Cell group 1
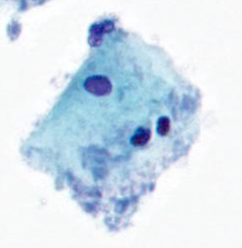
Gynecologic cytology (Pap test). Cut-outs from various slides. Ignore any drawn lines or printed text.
Intermediate squamous cell(s). Category: normal cellular component.
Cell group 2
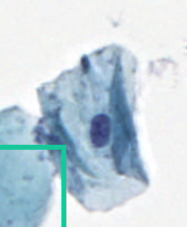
The finding here is superficial squamous cell(s).
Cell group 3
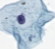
Seen here: intermediate squamous cell(s) (category: normal cellular component).
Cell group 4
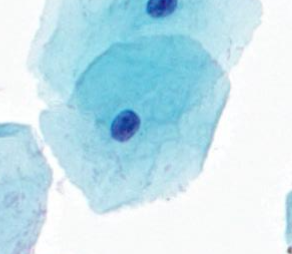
This shows intermediate squamous cell(s).
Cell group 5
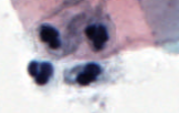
The finding here is neutrophil(s).
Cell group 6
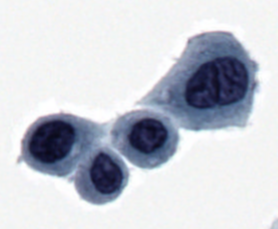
HSIL.